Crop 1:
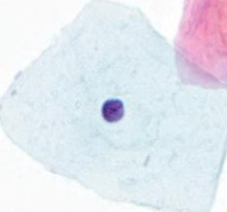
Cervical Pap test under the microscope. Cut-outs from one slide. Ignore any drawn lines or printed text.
Finding: superficial squamous cell(s)
Category: normal cellular component
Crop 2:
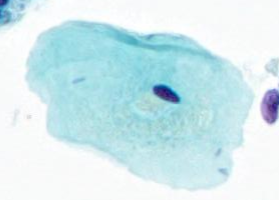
Finding: superficial squamous cell(s)
Category: normal cellular component